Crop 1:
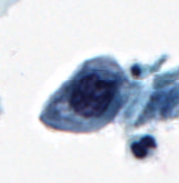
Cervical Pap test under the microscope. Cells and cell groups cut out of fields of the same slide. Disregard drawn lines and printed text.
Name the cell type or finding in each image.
The finding here is atypical squamous cells, cannot exclude HSIL (ASC-H).
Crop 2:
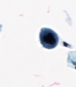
This shows ASC-US.